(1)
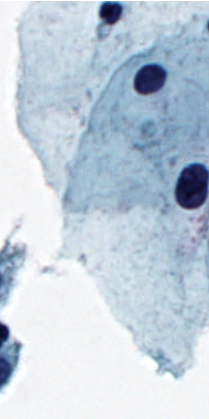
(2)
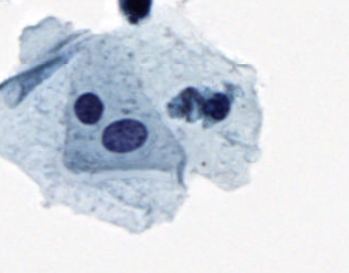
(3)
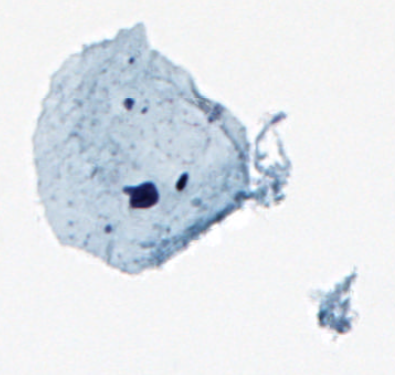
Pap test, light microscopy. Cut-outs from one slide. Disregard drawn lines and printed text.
Image 1: intermediate squamous cell(s)
Image 2: intermediate squamous cell(s)
Image 3: superficial squamous cell(s)